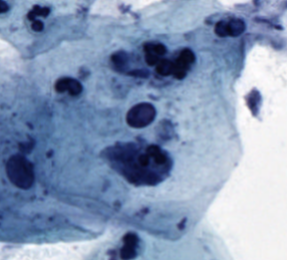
Papanicolaou-stained cervical cytology.
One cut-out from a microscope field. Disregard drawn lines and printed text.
Interpretation: ASC-US.